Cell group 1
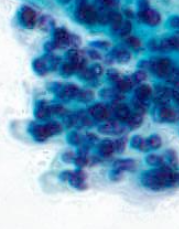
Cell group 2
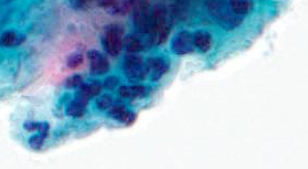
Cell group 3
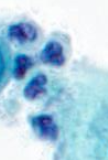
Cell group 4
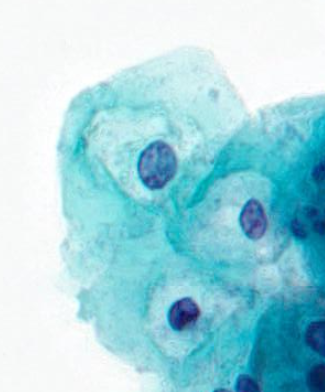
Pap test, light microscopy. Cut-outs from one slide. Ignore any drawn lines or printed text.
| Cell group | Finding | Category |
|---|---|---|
| 1 | polymorphonuclear neutrophil(s) | - |
| 2 | polymorphonuclear neutrophil(s) | - |
| 3 | polymorphonuclear neutrophil(s) | - |
| 4 | LSIL | epithelial cell abnormality, squamous |